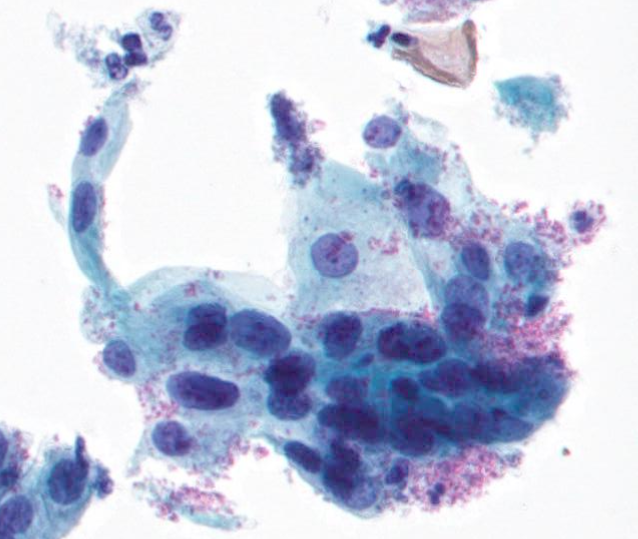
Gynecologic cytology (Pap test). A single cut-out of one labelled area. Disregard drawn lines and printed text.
Finding: squamous metaplasia
Category: non-neoplastic finding